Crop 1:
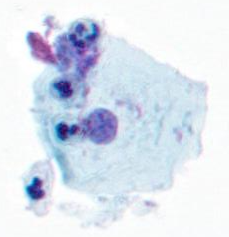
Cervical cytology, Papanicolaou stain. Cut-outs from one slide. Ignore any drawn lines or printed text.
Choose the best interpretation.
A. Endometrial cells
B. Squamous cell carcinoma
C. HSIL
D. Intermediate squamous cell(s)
D. Intermediate squamous cell(s)
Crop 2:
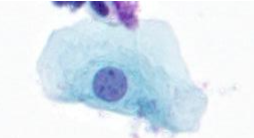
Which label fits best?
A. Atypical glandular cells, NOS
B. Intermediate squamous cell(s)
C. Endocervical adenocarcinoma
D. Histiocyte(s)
B. Intermediate squamous cell(s)
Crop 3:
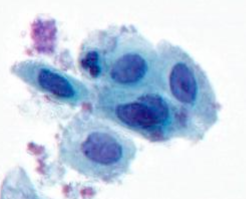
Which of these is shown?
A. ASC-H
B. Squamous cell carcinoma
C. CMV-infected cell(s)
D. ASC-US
A. ASC-H